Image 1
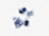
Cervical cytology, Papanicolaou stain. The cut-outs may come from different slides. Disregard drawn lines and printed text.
Finding: polymorphonuclear neutrophil(s)
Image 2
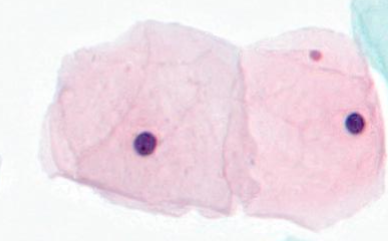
Finding: superficial squamous cell(s)
Category: normal cellular component
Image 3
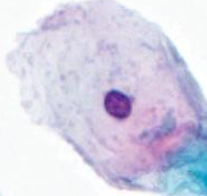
Finding: superficial squamous cell(s)
Category: normal cellular component